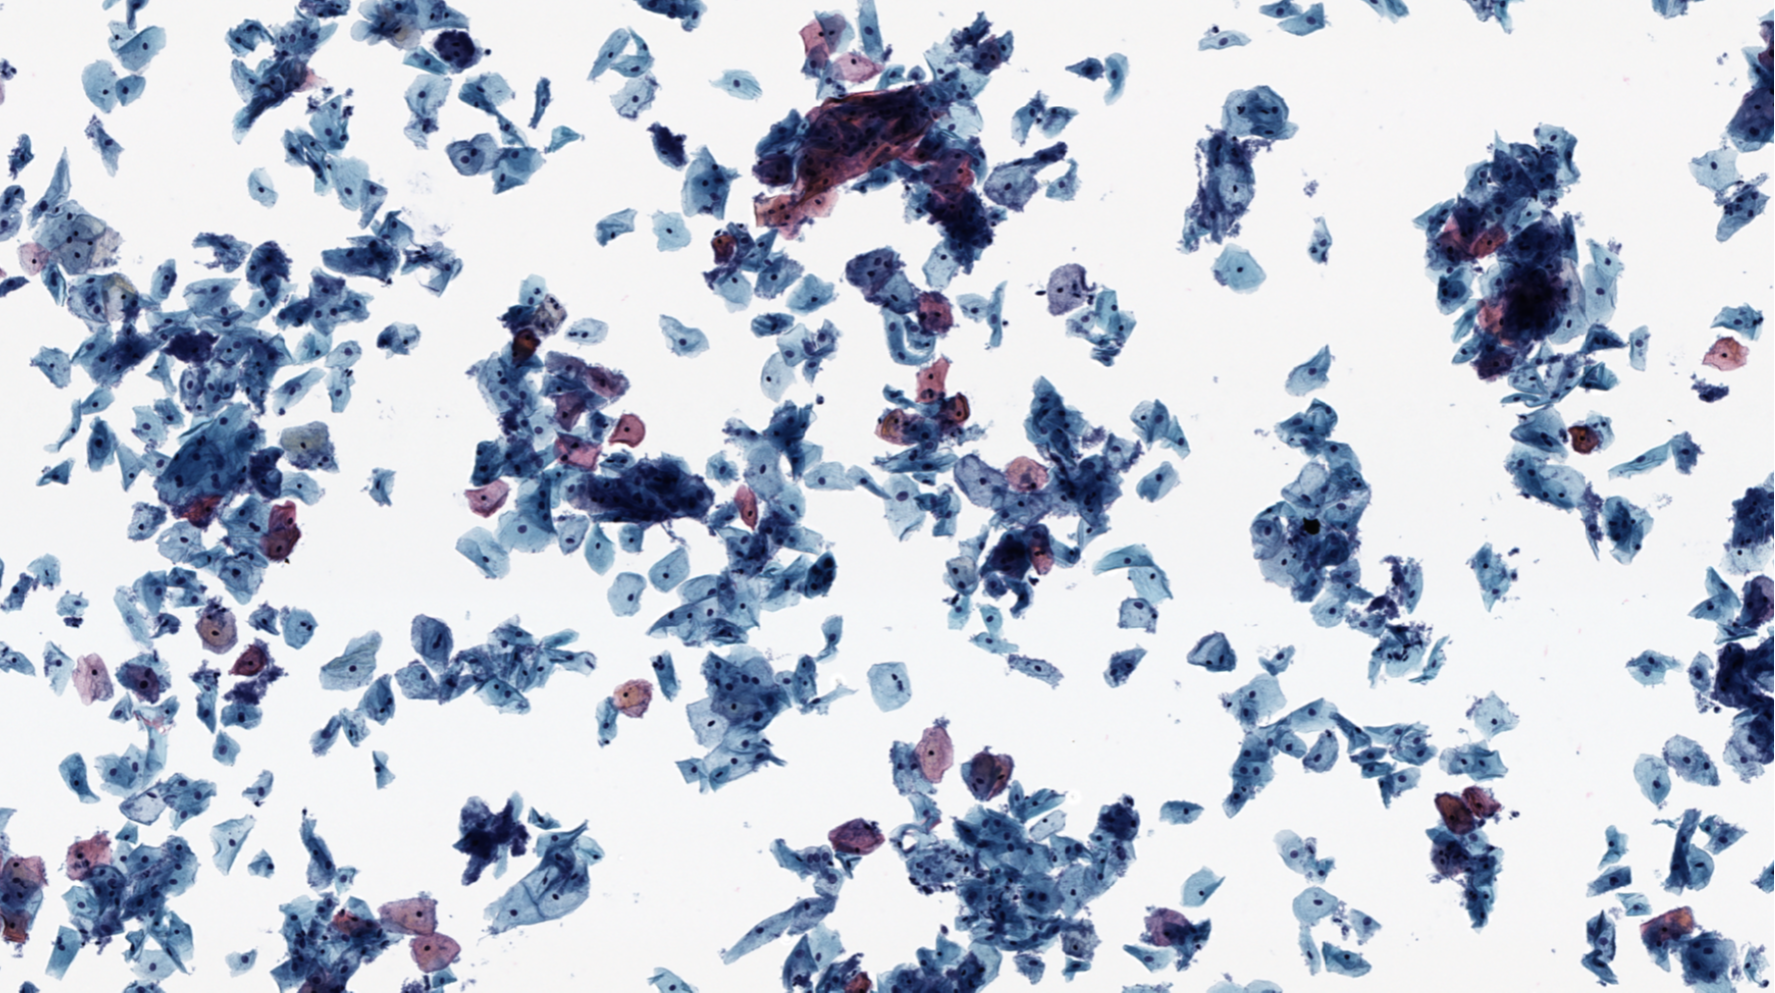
Pap test, light microscopy.
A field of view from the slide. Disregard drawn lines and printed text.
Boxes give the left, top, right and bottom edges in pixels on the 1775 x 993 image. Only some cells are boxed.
1. Gardnerella vaginalis: left=747, top=253, right=803, bottom=306
2. Gardnerella vaginalis: left=834, top=241, right=906, bottom=300